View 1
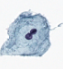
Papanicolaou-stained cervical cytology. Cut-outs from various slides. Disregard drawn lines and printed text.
Interpretation: squamous cell(s) with a perinuclear halo.
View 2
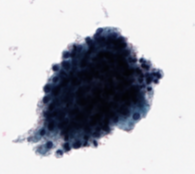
Interpretation: endocervical glandular cell(s).
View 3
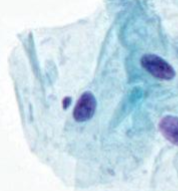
Interpretation: intermediate squamous cell(s).
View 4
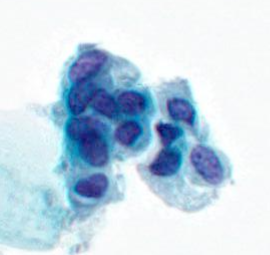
Interpretation: endocervical cells with repair.
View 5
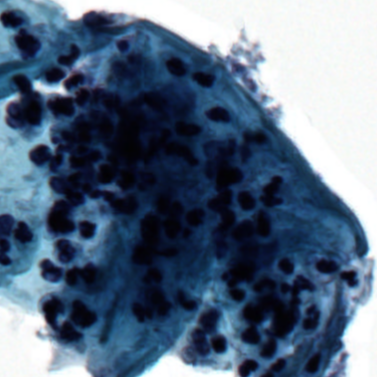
The finding here is polymorphonuclear neutrophil(s).
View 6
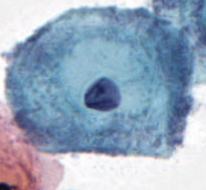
Intermediate squamous cell(s).
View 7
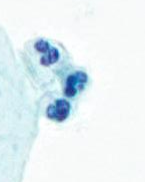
Interpretation: polymorphonuclear neutrophil(s).
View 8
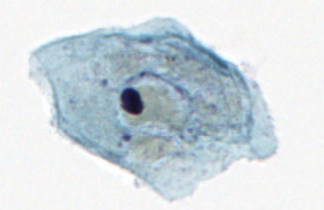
This shows superficial squamous cell(s).